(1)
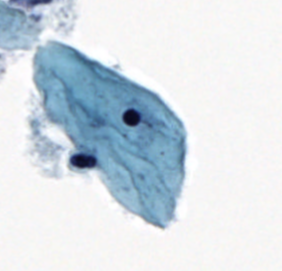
Cervical Pap test under the microscope.
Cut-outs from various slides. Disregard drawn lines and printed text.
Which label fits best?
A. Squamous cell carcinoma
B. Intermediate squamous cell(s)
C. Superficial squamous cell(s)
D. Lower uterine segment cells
C. Superficial squamous cell(s)
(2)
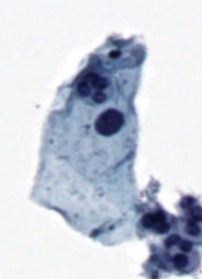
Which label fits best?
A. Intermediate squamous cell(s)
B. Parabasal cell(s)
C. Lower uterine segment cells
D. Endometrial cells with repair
A. Intermediate squamous cell(s)